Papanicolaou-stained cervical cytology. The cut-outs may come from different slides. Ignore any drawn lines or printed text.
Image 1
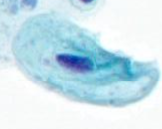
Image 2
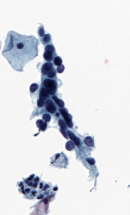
{"image_1": "ASC-US", "image_2": "HSIL"}